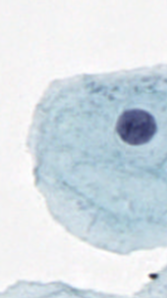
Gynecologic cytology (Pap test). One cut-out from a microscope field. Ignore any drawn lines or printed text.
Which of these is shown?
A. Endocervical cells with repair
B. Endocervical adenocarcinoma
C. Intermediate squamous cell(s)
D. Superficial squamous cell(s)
C. Intermediate squamous cell(s)